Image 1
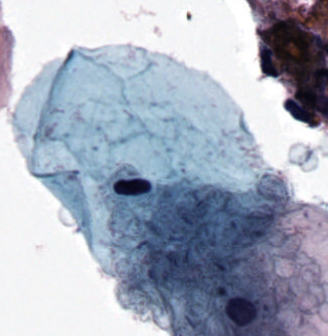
Papanicolaou-stained cervical cytology.
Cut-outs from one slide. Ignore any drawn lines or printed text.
Seen here: intermediate squamous cell(s) (category: normal cellular component).
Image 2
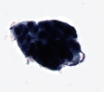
The finding here is endometrial cells.
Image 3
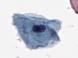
Intermediate squamous cell(s).